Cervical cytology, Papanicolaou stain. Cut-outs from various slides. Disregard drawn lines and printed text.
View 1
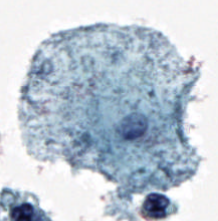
Read as intermediate squamous cell(s).
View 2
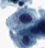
Seen here: ASC-H (category: epithelial cell abnormality, squamous).
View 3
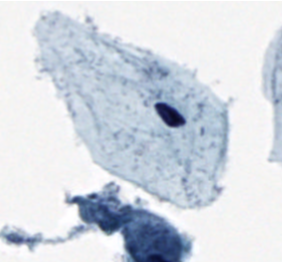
Read as superficial squamous cell(s).
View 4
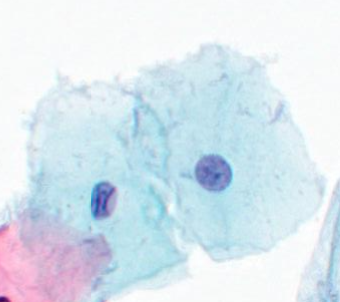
The finding here is intermediate squamous cell(s).
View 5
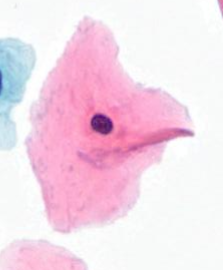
This shows superficial squamous cell(s).
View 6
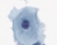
This shows intermediate squamous cell(s).
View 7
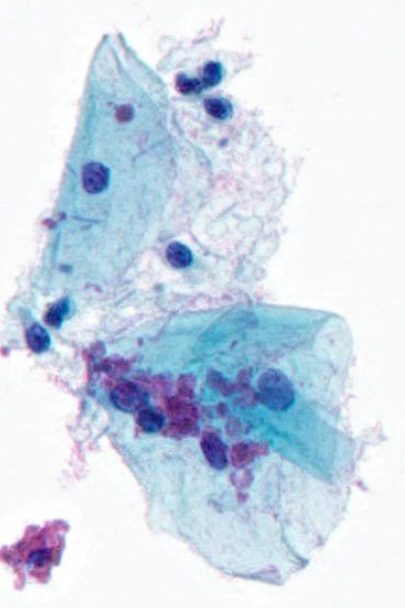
Read as intermediate squamous cell(s).
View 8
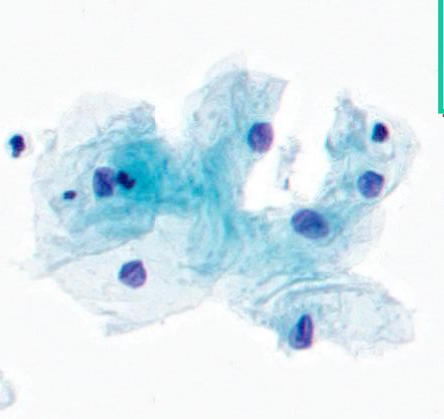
Read as intermediate squamous cell(s).